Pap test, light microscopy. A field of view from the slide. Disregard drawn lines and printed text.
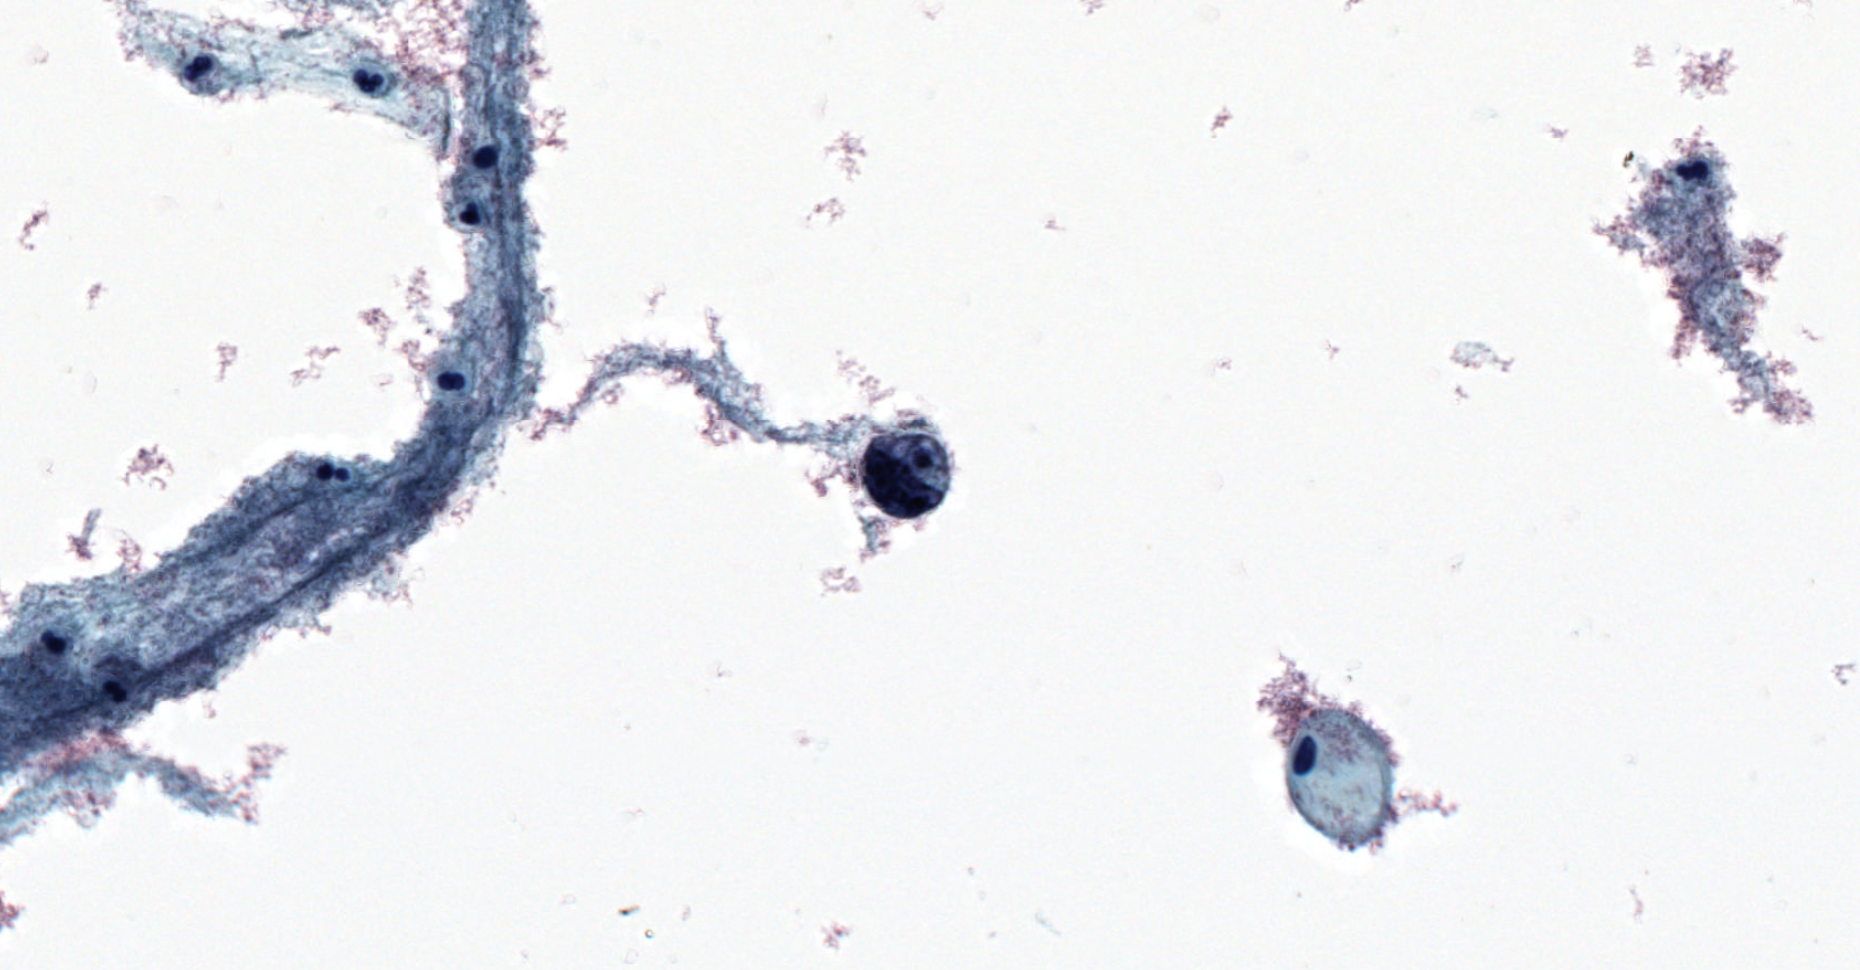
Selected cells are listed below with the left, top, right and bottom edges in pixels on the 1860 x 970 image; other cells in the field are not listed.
- left=758, top=351, right=1027, bottom=571: endocervical adenocarcinoma
- left=1248, top=657, right=1460, bottom=897: parabasal cell(s)